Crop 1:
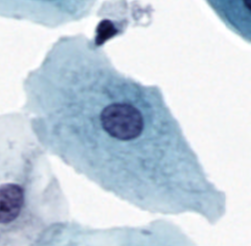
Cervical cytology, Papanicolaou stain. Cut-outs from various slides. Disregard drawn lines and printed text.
Seen here: intermediate squamous cell(s) (category: normal cellular component).
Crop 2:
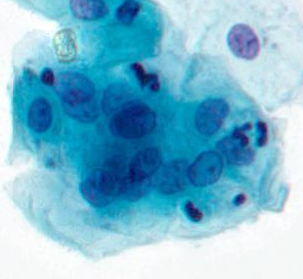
Seen here: squamous metaplasia (category: non-neoplastic finding).
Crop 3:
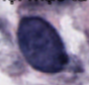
Interpretation: endometrial cells.
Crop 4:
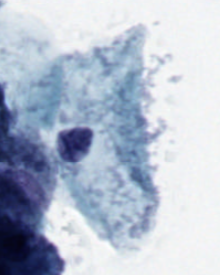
Seen here: intermediate squamous cell(s) (category: normal cellular component).
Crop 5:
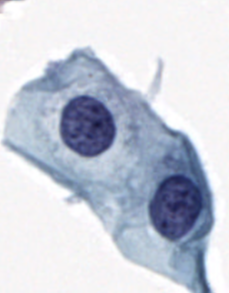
Interpretation: low-grade squamous intraepithelial lesion (LSIL).
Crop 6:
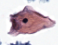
Superficial squamous cell(s).